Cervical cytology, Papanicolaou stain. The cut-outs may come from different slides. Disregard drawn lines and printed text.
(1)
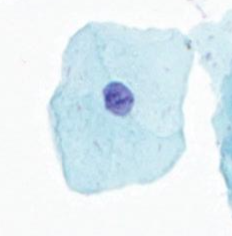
Seen here: intermediate squamous cell(s) (category: normal cellular component).
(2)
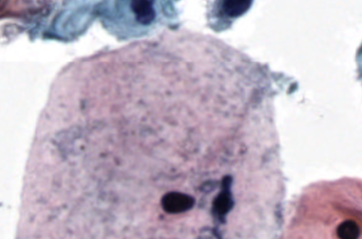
The finding here is superficial squamous cell(s).
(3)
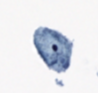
Gardnerella vaginalis. Category: organism.
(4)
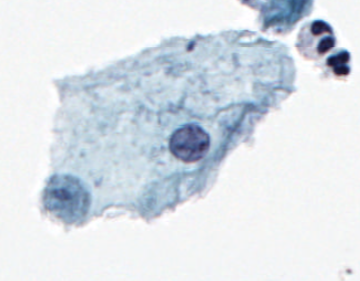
Interpretation: intermediate squamous cell(s).
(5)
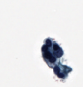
Read as atypical glandular cells, not otherwise specified (AGC-NOS).